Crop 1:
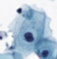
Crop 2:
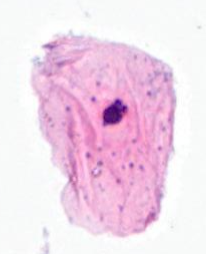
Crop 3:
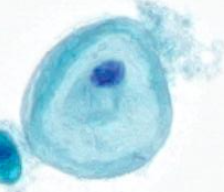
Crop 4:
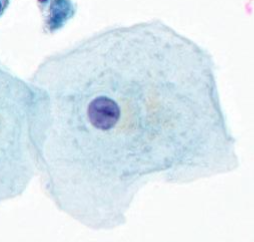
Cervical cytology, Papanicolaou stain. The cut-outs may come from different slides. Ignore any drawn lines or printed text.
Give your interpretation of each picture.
Crop 1: intermediate squamous cell(s)
Crop 2: superficial squamous cell(s)
Crop 3: intermediate squamous cell(s)
Crop 4: intermediate squamous cell(s)